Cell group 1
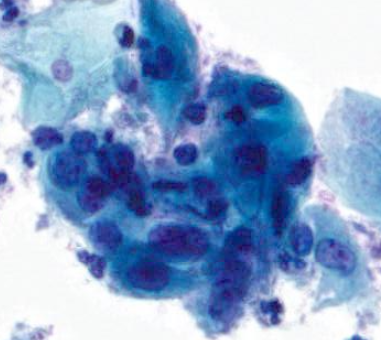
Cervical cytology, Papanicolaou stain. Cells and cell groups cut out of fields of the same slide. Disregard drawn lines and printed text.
Finding: ASC-H
Category: epithelial cell abnormality, squamous
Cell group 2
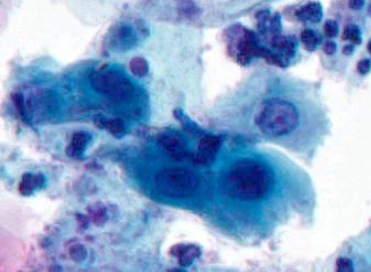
Finding: ASC-H
Category: epithelial cell abnormality, squamous
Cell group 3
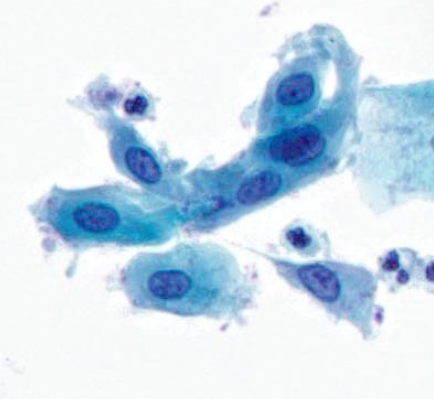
Finding: squamous metaplasia
Category: non-neoplastic finding
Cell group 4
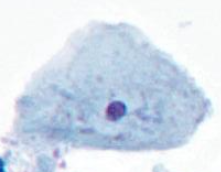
Finding: superficial squamous cell(s)
Category: normal cellular component